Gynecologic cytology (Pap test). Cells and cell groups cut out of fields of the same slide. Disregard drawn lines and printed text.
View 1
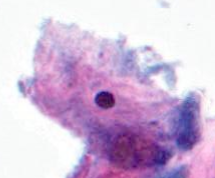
The finding here is Gardnerella vaginalis.
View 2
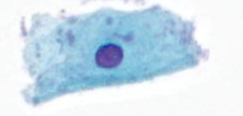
Seen here: intermediate squamous cell(s) (category: normal cellular component).
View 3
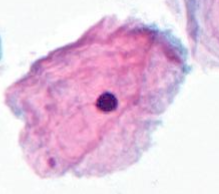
Seen here: superficial squamous cell(s) (category: normal cellular component).